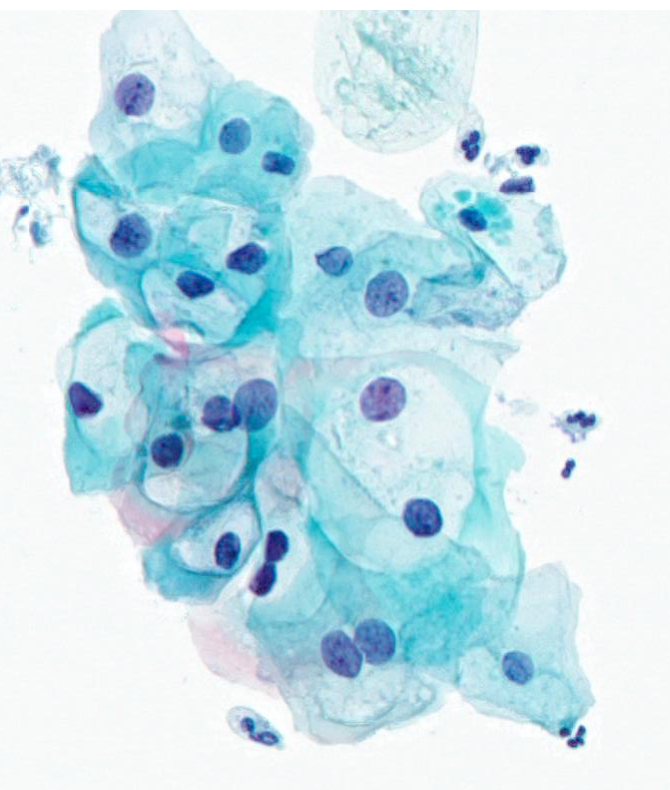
Cervical cytology, Papanicolaou stain.
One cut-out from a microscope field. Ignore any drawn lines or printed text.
Seen here: low-grade squamous intraepithelial lesion (LSIL) (category: epithelial cell abnormality, squamous).